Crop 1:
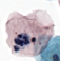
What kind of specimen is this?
Cervical cytology, Papanicolaou stain.
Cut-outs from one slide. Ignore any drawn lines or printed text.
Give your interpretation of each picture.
This shows superficial squamous cell(s).
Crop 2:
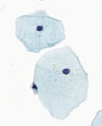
Superficial squamous cell(s). Category: normal cellular component.
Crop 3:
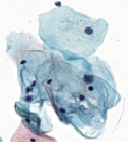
This shows intermediate squamous cell(s).
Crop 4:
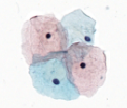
The finding here is superficial squamous cell(s).